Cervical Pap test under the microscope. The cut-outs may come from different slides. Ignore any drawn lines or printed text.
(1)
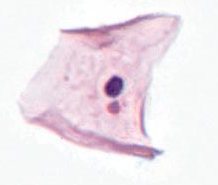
This shows superficial squamous cell(s).
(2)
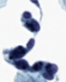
Interpretation: high-grade squamous intraepithelial lesion (HSIL).